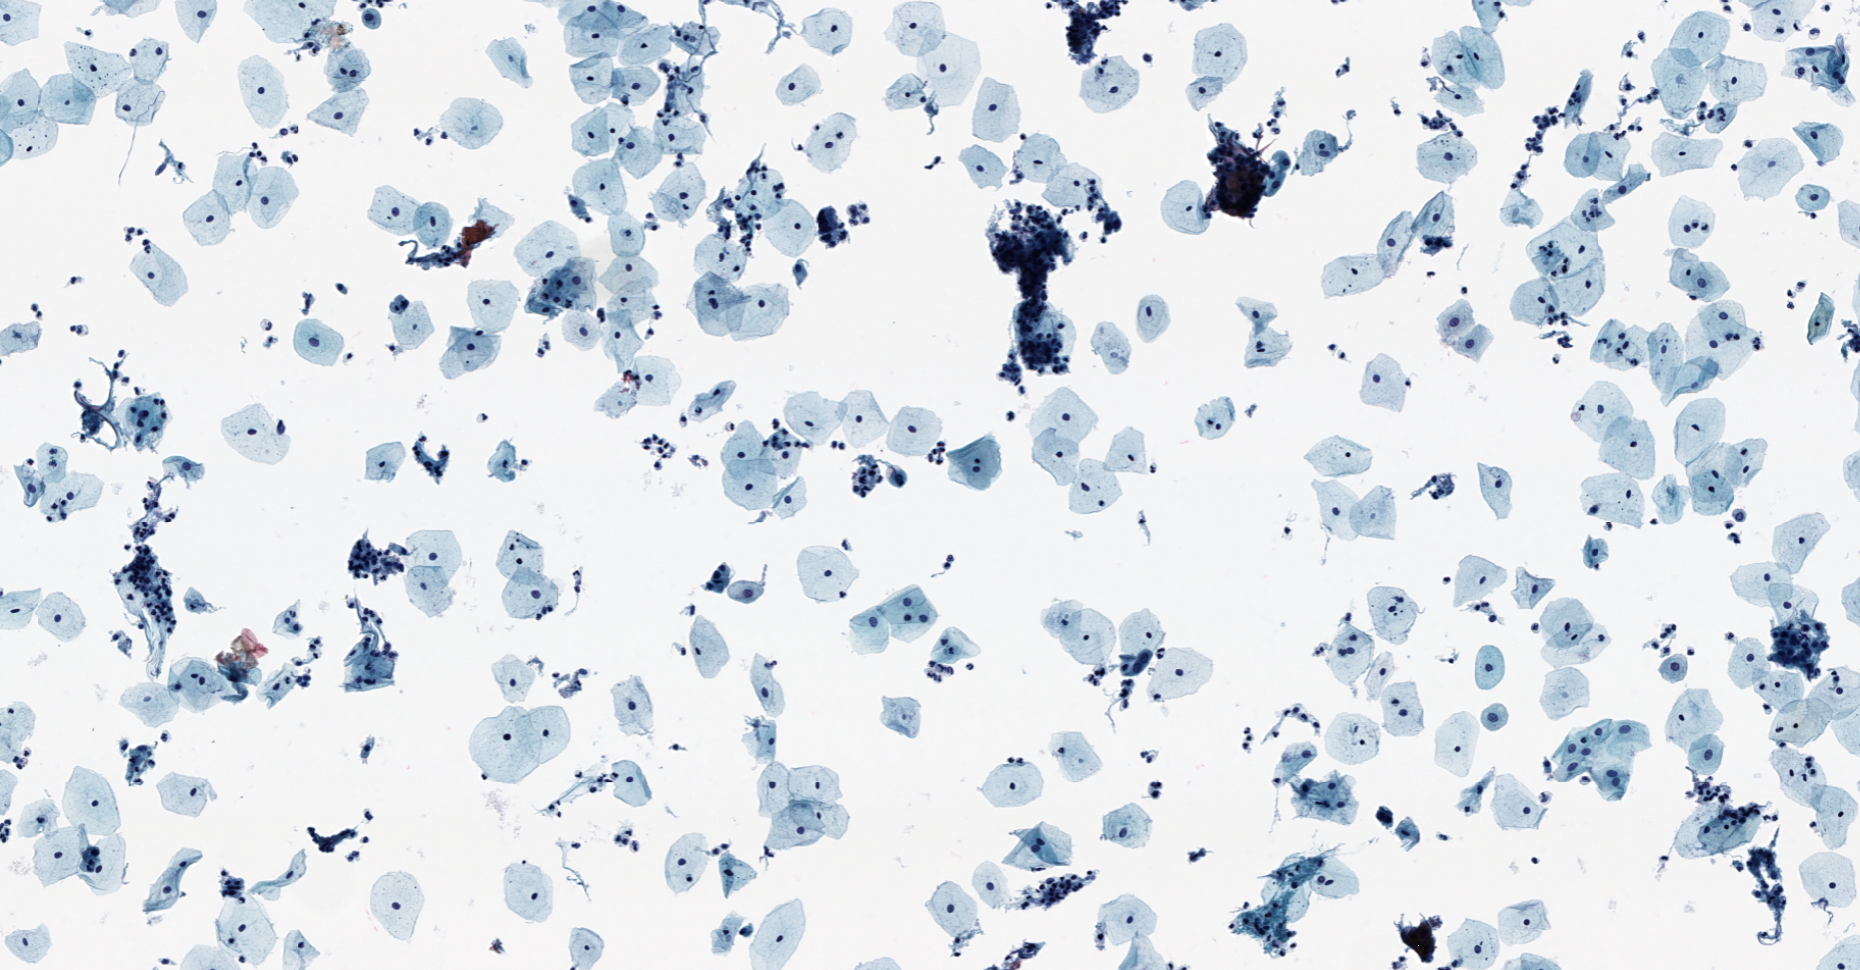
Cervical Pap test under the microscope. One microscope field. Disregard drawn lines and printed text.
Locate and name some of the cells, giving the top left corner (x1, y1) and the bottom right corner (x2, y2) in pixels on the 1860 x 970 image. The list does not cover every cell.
1. Parabasal cell(s): x1=346, y1=8, x2=412, y2=50
2. Squamous metaplasia: x1=683, y1=545, x2=742, y2=603
3. Squamous metaplasia: x1=1102, y1=637, x2=1169, y2=687